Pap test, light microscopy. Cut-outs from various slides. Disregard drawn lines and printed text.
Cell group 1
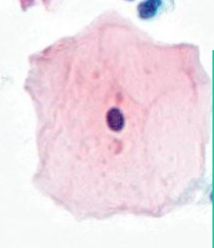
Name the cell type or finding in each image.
Interpretation: superficial squamous cell(s).
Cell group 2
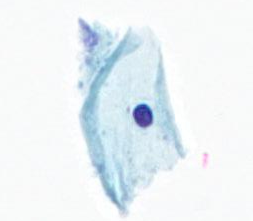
Superficial squamous cell(s).
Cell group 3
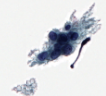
High-grade squamous intraepithelial lesion (HSIL). Category: epithelial cell abnormality, squamous.
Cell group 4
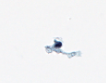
Interpretation: neutrophil(s).
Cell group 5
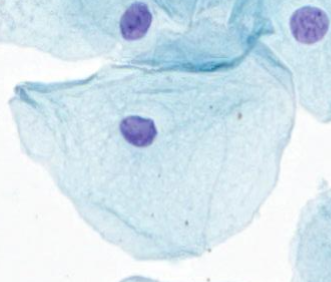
Intermediate squamous cell(s).
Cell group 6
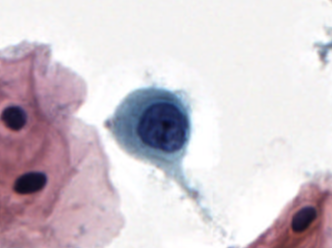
Read as squamous metaplasia.
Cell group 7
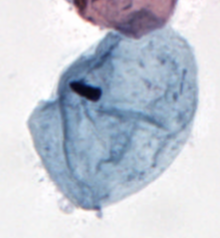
The finding here is intermediate squamous cell(s).
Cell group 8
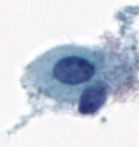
Parabasal cell(s).